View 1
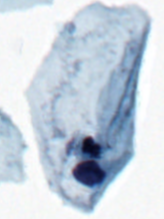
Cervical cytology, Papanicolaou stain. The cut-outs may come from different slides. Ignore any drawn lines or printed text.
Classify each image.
The finding here is intermediate squamous cell(s).
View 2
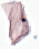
Superficial squamous cell(s).
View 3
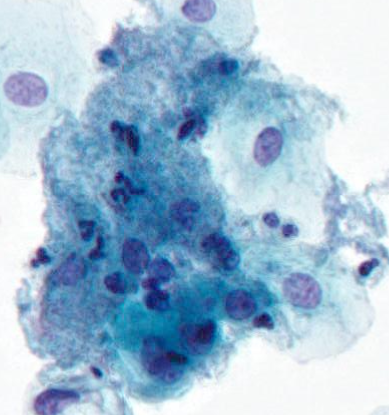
Seen here: Gardnerella vaginalis (shift in flora suggestive of bacterial vaginosis) (category: organism).
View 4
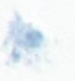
This shows Trichomonas vaginalis.
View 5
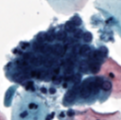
Read as endocervical glandular cell(s).
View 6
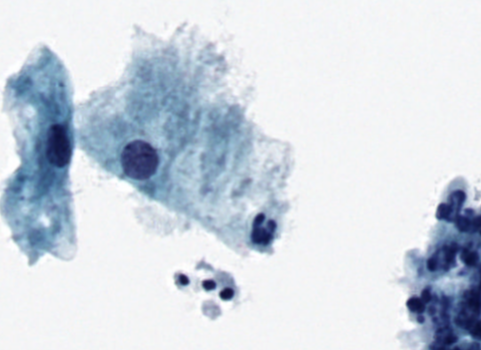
Seen here: intermediate squamous cell(s) (category: normal cellular component).